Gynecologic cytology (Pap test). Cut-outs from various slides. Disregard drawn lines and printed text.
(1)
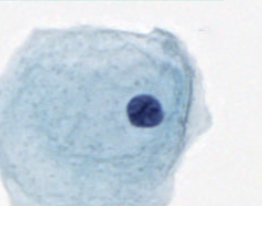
Read as intermediate squamous cell(s).
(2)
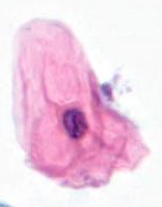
Keratotic change. Category: non-neoplastic finding.
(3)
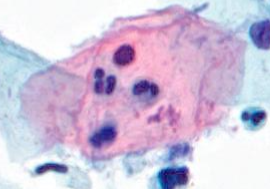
Superficial squamous cell(s).